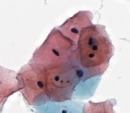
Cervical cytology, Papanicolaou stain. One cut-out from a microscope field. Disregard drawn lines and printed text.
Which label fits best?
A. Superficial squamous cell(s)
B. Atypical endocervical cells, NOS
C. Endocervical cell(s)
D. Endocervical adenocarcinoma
A. Superficial squamous cell(s)